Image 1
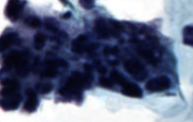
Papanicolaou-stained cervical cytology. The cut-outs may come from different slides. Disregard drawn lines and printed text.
{"finding": "neutrophil(s)"}
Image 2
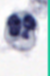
{"finding": "neutrophil(s)"}
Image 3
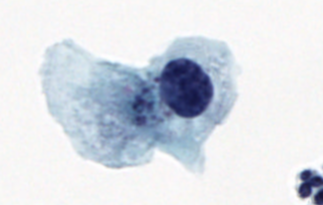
{"finding": "ASC-H", "category": "epithelial cell abnormality, squamous"}